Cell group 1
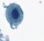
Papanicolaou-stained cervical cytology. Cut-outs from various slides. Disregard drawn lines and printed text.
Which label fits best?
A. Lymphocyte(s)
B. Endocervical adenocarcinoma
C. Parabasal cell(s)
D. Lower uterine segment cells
C. Parabasal cell(s)
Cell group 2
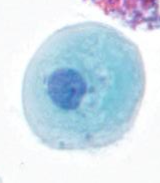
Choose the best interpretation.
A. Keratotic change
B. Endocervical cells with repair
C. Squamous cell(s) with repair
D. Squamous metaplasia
D. Squamous metaplasia